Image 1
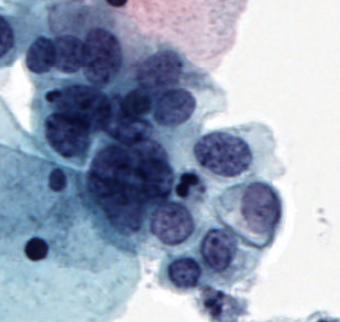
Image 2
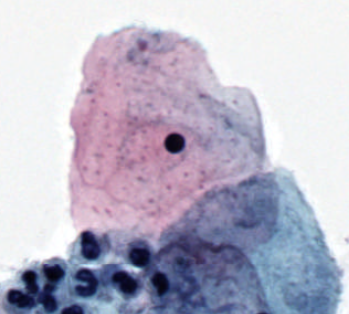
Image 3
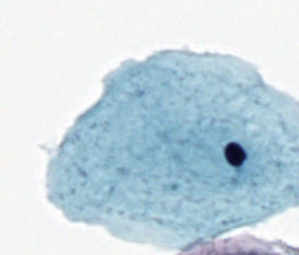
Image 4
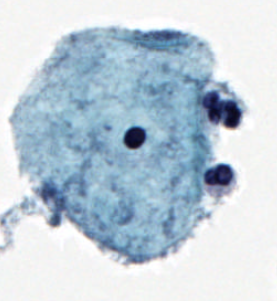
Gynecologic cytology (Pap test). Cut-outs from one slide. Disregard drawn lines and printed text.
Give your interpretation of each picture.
Image 1: high-grade squamous intraepithelial lesion (HSIL)
Image 2: superficial squamous cell(s)
Image 3: superficial squamous cell(s)
Image 4: superficial squamous cell(s)